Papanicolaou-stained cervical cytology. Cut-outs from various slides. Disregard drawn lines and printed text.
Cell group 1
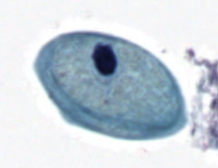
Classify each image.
Squamous metaplasia.
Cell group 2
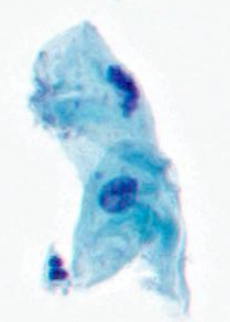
Read as atypical squamous cells of undetermined significance (ASC-US).
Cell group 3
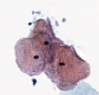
The finding here is superficial squamous cell(s).
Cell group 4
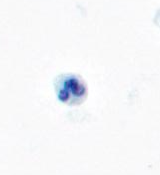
This shows polymorphonuclear neutrophil(s).
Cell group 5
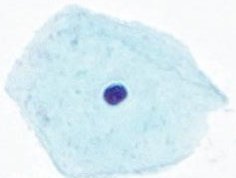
Interpretation: superficial squamous cell(s).
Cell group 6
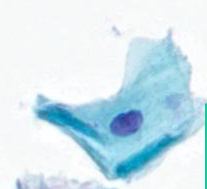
Read as intermediate squamous cell(s).